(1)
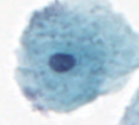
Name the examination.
Cervical cytology, Papanicolaou stain.
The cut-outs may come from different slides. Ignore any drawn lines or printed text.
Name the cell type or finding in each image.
This shows superficial squamous cell(s).
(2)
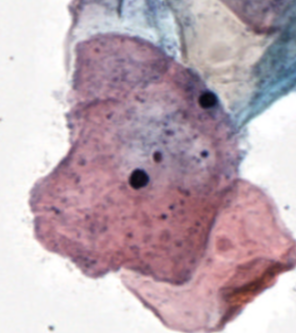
The finding here is superficial squamous cell(s).